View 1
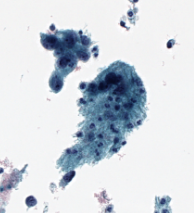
Pap test, light microscopy.
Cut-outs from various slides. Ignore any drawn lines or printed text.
Read as high-grade squamous intraepithelial lesion (HSIL).
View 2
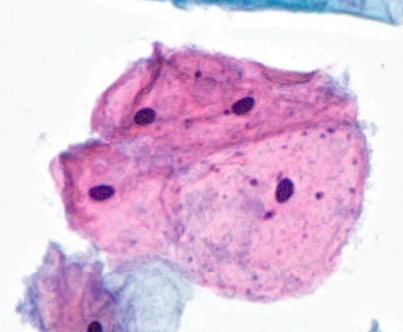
Interpretation: superficial squamous cell(s).